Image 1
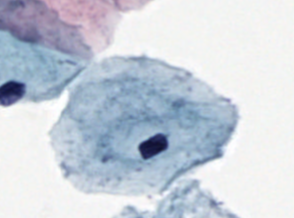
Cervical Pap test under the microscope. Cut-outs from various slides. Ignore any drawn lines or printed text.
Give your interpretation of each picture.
This shows intermediate squamous cell(s).
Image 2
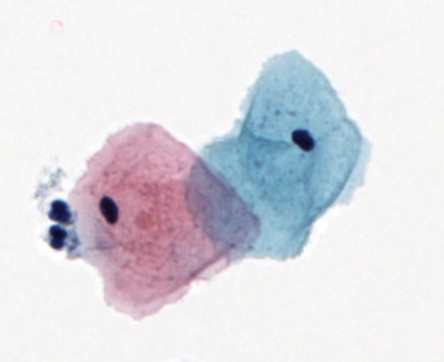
This shows superficial squamous cell(s).
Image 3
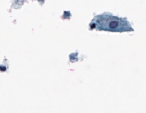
The finding here is Trichomonas vaginalis.
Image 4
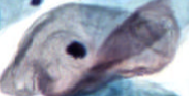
Interpretation: superficial squamous cell(s).
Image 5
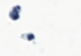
This shows polymorphonuclear neutrophil(s).